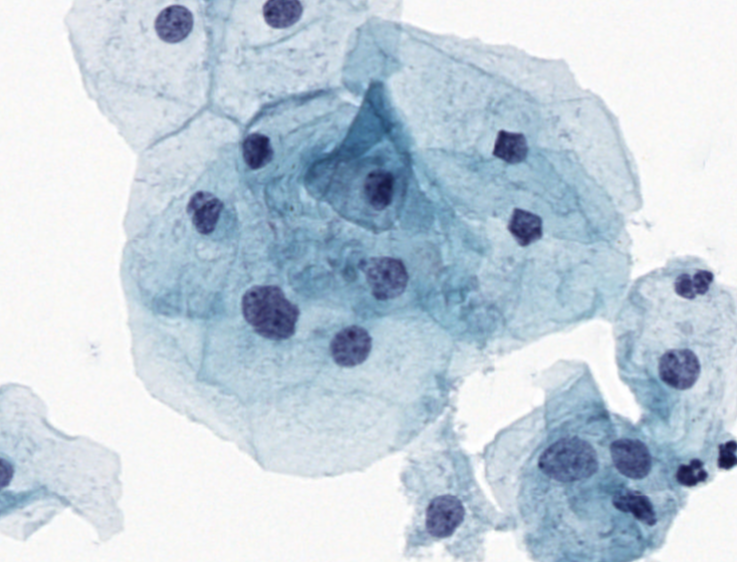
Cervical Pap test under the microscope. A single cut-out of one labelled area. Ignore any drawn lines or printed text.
This shows intermediate squamous cell(s).